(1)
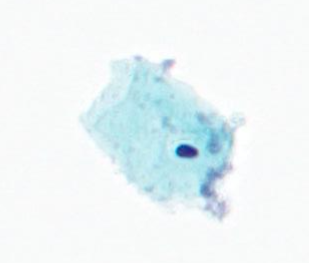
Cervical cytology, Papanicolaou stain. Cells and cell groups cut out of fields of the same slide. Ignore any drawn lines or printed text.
Read as superficial squamous cell(s).
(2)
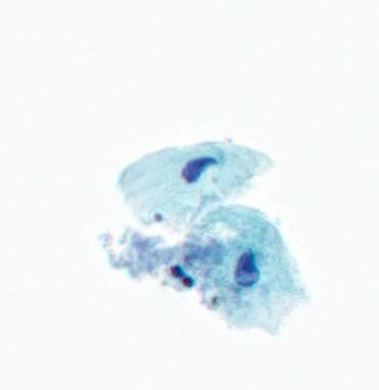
Interpretation: intermediate squamous cell(s).
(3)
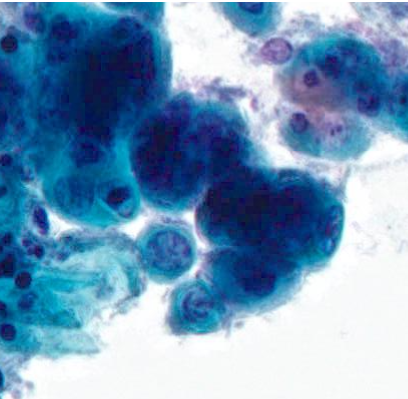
This shows cell(s) infected with herpes simplex virus (HSV).